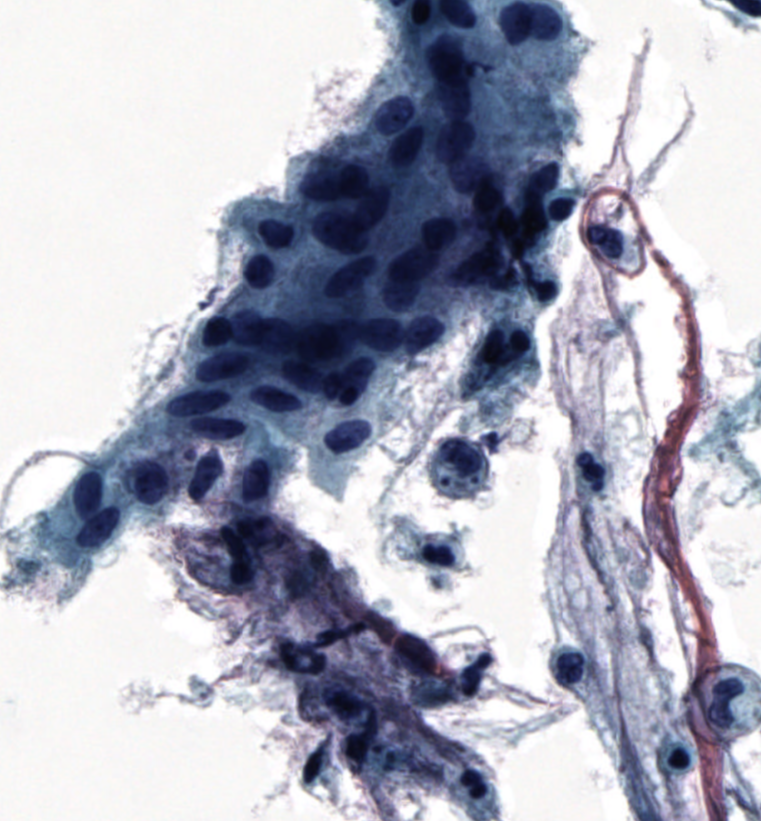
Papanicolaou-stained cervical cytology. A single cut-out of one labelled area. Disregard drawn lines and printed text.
{"finding": "ASC-H", "category": "epithelial cell abnormality, squamous"}